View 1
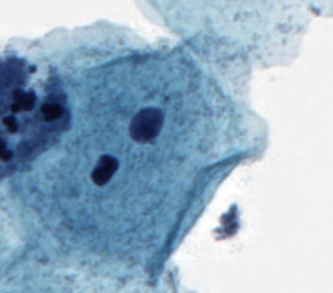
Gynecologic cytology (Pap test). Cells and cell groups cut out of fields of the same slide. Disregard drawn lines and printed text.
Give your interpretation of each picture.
Intermediate squamous cell(s).
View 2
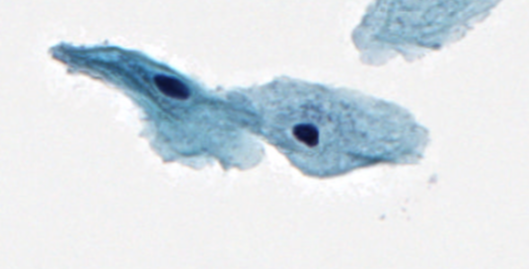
Interpretation: intermediate squamous cell(s).
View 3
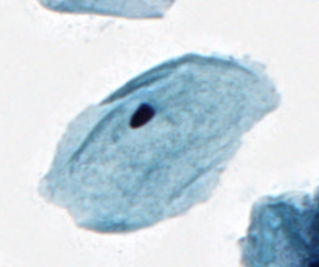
Seen here: superficial squamous cell(s) (category: normal cellular component).
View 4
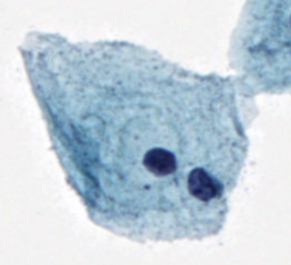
This shows intermediate squamous cell(s).